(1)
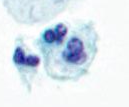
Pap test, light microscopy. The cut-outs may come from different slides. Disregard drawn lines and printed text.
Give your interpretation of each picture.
Read as neutrophil(s).
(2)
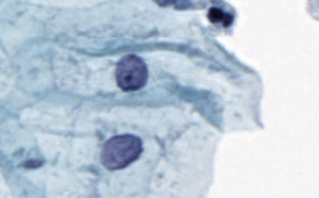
Seen here: intermediate squamous cell(s) (category: normal cellular component).
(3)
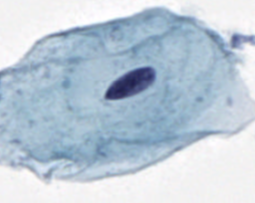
Interpretation: intermediate squamous cell(s).
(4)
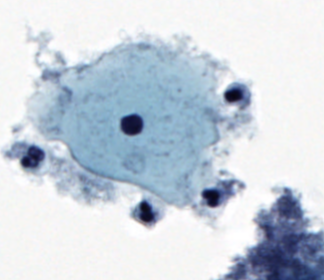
Read as superficial squamous cell(s).